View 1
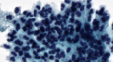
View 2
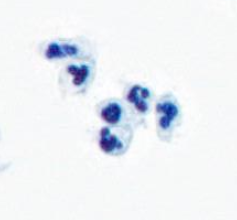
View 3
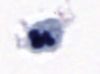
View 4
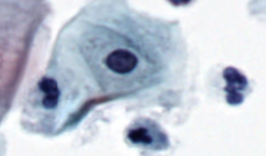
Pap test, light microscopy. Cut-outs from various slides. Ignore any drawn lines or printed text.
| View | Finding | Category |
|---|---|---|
| 1 | neutrophil(s) | - |
| 2 | neutrophil(s) | - |
| 3 | neutrophil(s) | - |
| 4 | intermediate squamous cell(s) | normal cellular component |